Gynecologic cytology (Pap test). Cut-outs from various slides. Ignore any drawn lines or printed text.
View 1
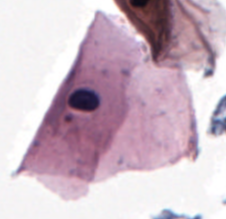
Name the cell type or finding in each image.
Read as superficial squamous cell(s).
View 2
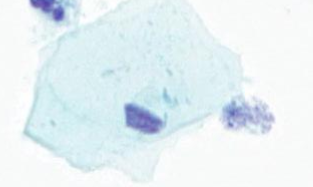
This shows intermediate squamous cell(s).
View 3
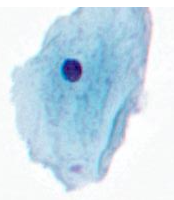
Superficial squamous cell(s). Category: normal cellular component.
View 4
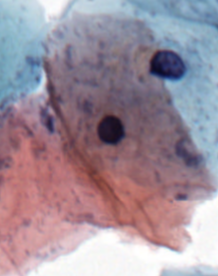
Superficial squamous cell(s). Category: normal cellular component.
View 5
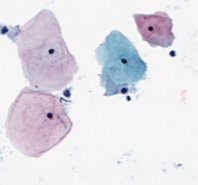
Superficial squamous cell(s). Category: normal cellular component.